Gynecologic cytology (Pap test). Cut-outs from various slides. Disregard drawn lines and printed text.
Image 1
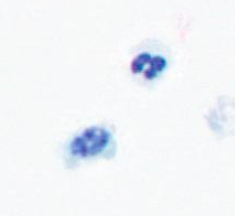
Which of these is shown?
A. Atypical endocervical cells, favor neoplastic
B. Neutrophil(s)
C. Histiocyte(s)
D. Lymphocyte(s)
B. Neutrophil(s)
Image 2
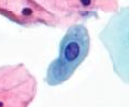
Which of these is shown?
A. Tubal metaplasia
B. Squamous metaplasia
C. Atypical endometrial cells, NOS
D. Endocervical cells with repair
B. Squamous metaplasia
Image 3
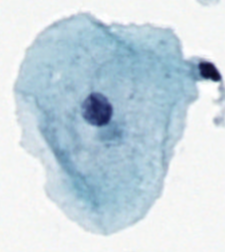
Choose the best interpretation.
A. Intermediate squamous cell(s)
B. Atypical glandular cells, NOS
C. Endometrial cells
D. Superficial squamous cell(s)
A. Intermediate squamous cell(s)